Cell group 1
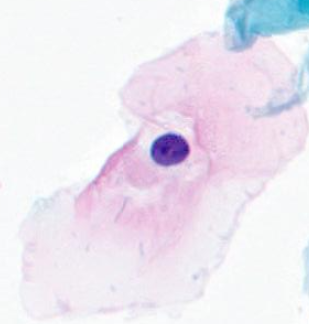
Pap test, light microscopy.
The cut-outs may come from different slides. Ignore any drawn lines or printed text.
The finding here is intermediate squamous cell(s).
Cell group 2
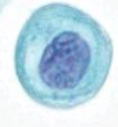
Seen here: high-grade squamous intraepithelial lesion (HSIL) (category: epithelial cell abnormality, squamous).
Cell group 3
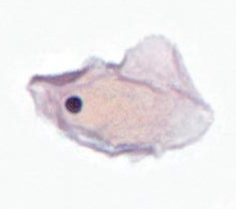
Interpretation: superficial squamous cell(s).
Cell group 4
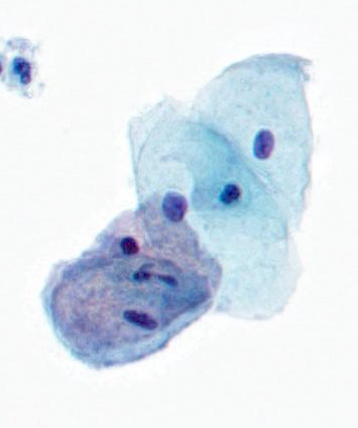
This shows superficial squamous cell(s).
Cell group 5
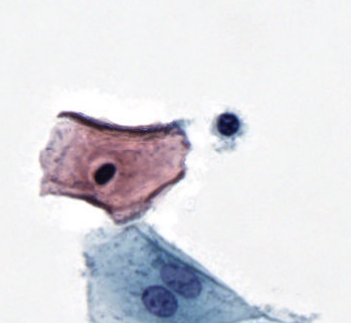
Read as squamous cell(s) with a perinuclear halo.